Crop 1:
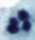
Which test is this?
Pap test, light microscopy.
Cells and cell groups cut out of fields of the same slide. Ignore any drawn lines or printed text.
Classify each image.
The finding here is polymorphonuclear neutrophil(s).
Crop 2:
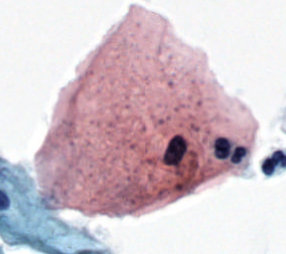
The finding here is superficial squamous cell(s).